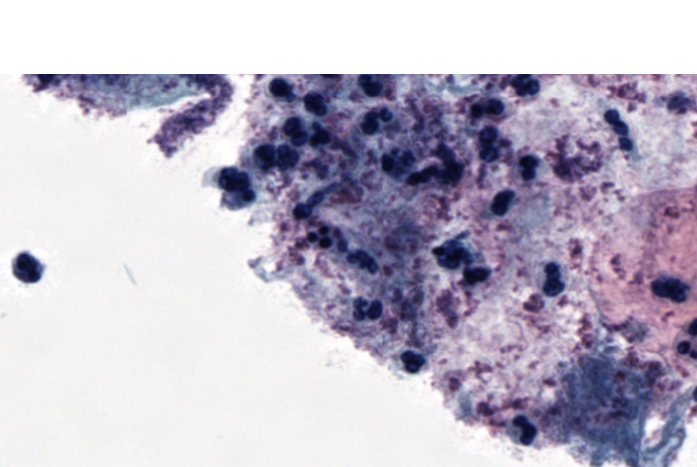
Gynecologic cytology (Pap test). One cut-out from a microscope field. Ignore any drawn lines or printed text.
{"finding": "neutrophil(s)"}